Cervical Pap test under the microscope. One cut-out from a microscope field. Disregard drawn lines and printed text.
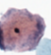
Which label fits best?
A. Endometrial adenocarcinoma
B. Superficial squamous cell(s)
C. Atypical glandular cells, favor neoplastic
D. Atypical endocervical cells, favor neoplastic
B. Superficial squamous cell(s)